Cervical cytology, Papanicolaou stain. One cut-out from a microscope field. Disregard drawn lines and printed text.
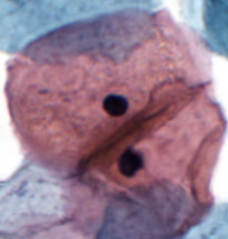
Finding: superficial squamous cell(s)
Category: normal cellular component